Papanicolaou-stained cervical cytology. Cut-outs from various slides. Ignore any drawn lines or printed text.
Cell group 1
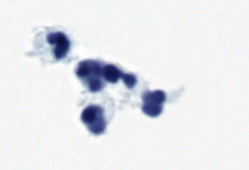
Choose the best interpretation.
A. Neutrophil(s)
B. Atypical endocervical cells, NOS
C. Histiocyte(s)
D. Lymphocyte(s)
A. Neutrophil(s)
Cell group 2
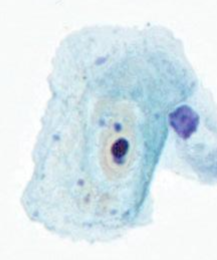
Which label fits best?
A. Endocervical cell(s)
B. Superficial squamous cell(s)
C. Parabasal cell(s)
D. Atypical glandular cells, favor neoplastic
B. Superficial squamous cell(s)
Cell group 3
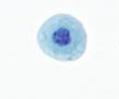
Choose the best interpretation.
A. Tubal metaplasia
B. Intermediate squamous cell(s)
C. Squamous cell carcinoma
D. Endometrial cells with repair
B. Intermediate squamous cell(s)